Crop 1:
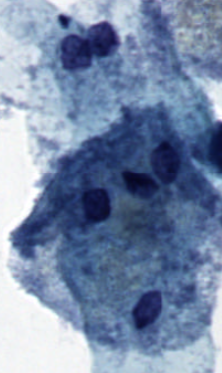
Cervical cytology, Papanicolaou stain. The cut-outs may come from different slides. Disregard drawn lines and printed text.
Seen here: Gardnerella vaginalis (shift in flora suggestive of bacterial vaginosis) (category: organism).
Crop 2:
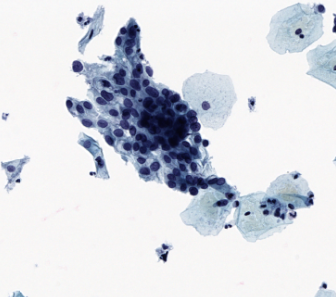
Atypical squamous cells, cannot exclude HSIL (ASC-H). Category: epithelial cell abnormality, squamous.
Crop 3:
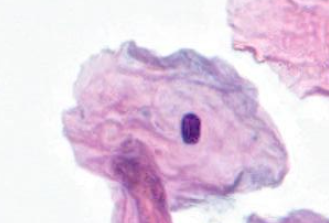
Superficial squamous cell(s).
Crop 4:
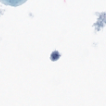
Interpretation: Trichomonas vaginalis.
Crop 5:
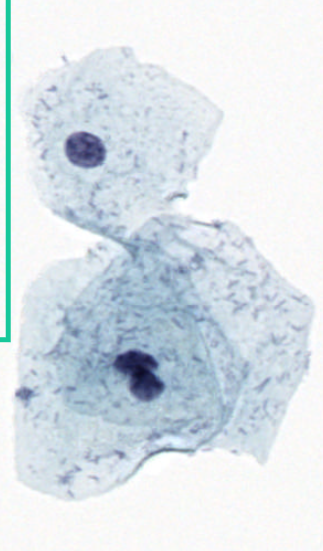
Intermediate squamous cell(s).
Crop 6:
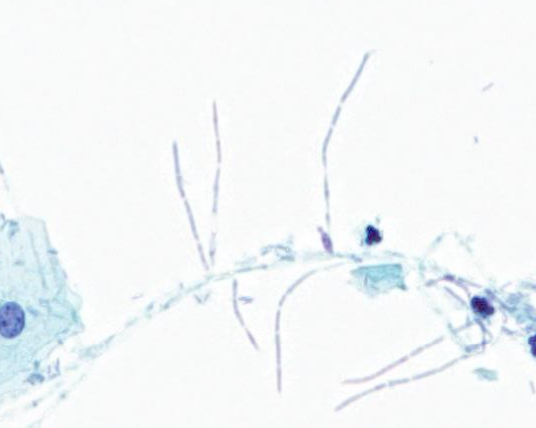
The finding here is Candida spp.
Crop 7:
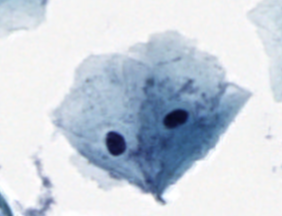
Superficial squamous cell(s).
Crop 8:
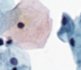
Superficial squamous cell(s). Category: normal cellular component.